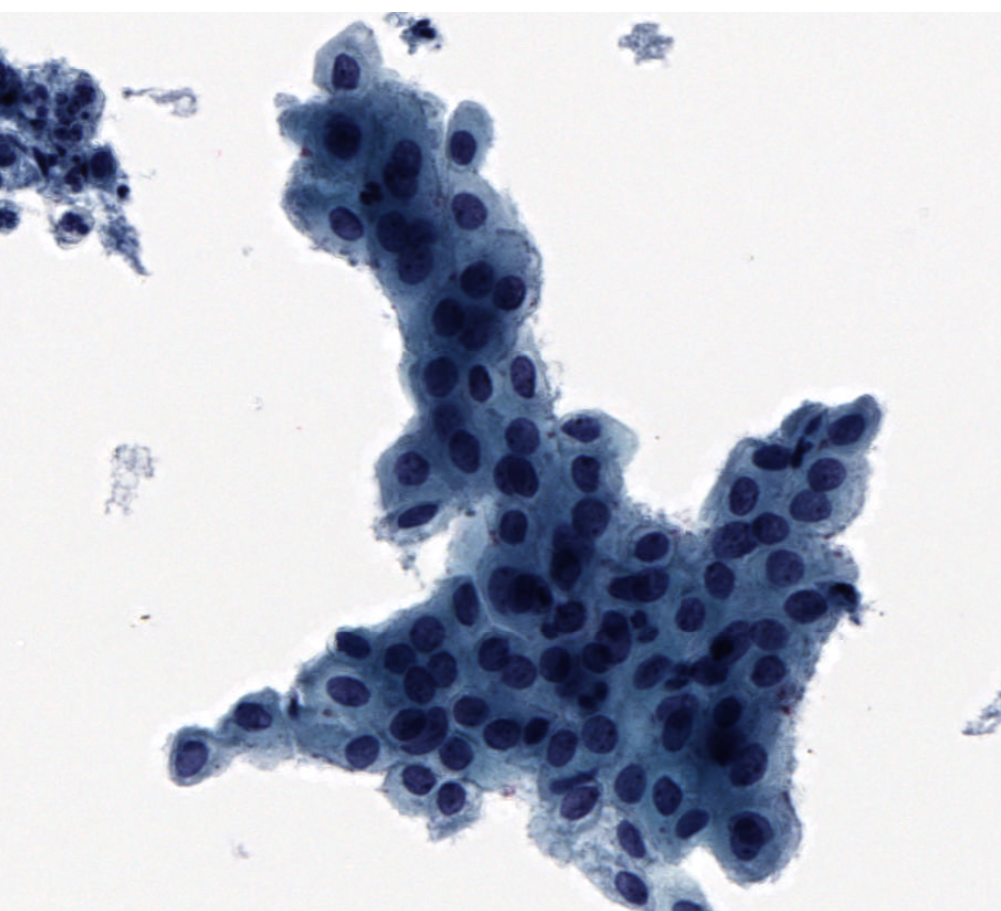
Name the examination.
Papanicolaou-stained cervical cytology.
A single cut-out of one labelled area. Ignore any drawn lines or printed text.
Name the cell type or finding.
Read as parabasal cell(s).